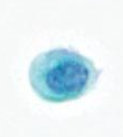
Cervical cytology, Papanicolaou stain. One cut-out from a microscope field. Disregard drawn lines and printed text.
Atypical squamous cells, cannot exclude HSIL (ASC-H). Category: epithelial cell abnormality, squamous.